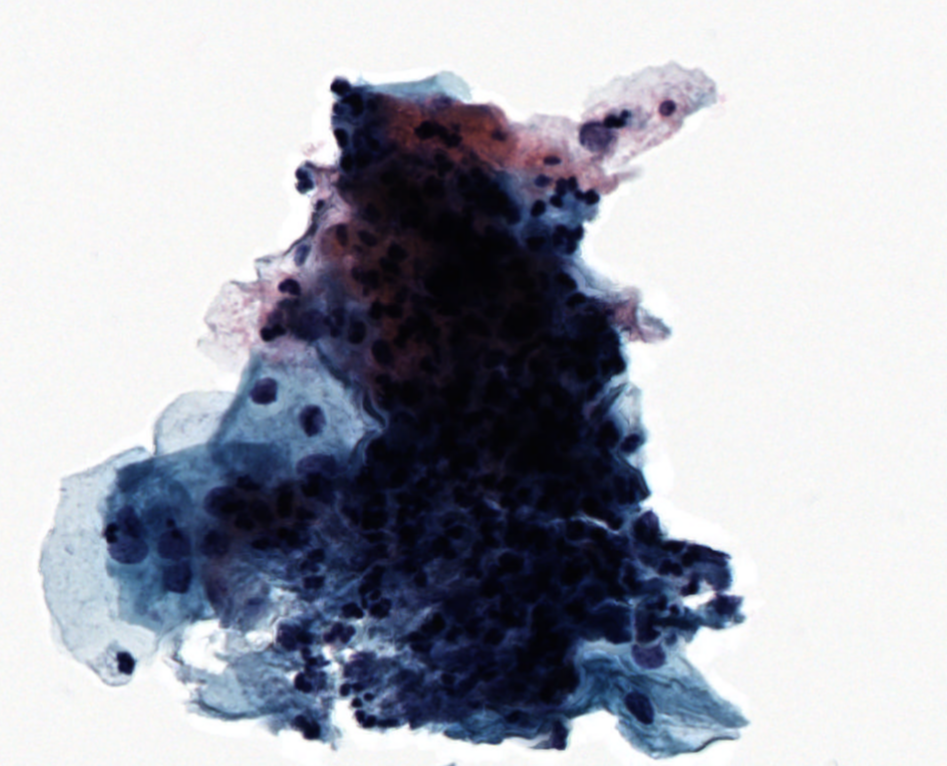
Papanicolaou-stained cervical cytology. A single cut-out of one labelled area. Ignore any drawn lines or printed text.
The finding here is endometrial cells.